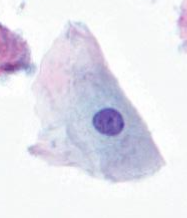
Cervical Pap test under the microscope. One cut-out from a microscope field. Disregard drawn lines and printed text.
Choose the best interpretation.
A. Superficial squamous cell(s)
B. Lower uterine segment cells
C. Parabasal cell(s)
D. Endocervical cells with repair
A. Superficial squamous cell(s)